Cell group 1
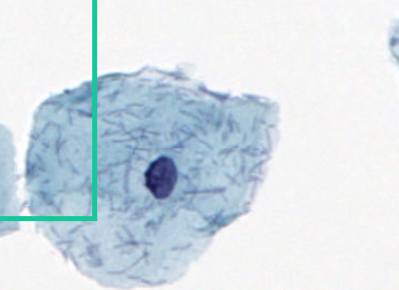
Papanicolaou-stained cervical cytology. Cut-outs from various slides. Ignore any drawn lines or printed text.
Finding: intermediate squamous cell(s)
Category: normal cellular component
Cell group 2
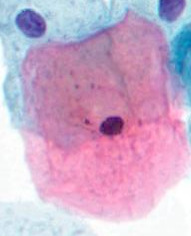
Finding: superficial squamous cell(s)
Category: normal cellular component
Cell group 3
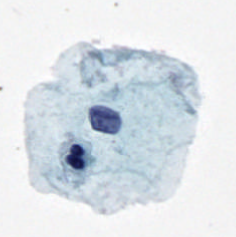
Finding: intermediate squamous cell(s)
Category: normal cellular component